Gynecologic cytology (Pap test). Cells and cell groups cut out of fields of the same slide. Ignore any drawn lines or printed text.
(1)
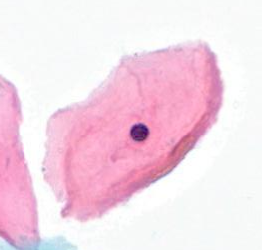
Seen here: superficial squamous cell(s) (category: normal cellular component).
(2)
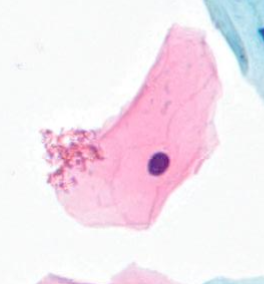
Seen here: superficial squamous cell(s) (category: normal cellular component).
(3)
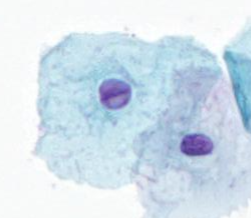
Seen here: intermediate squamous cell(s) (category: normal cellular component).
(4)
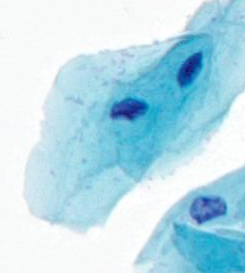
This shows intermediate squamous cell(s).